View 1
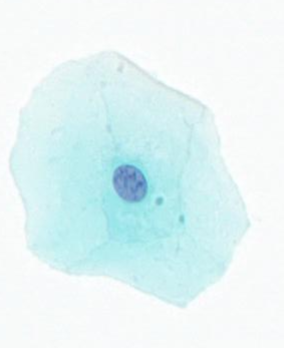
Gynecologic cytology (Pap test).
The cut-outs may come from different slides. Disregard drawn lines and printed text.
Intermediate squamous cell(s). Category: normal cellular component.
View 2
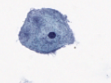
Read as Gardnerella vaginalis.
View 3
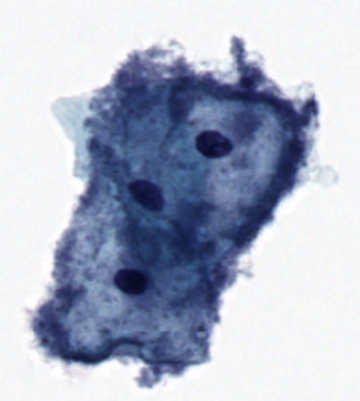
Gardnerella vaginalis.